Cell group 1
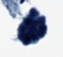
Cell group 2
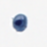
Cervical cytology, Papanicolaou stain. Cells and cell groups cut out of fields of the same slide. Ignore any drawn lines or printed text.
Cell group 1: basal cell(s)
Cell group 2: parabasal cell(s)